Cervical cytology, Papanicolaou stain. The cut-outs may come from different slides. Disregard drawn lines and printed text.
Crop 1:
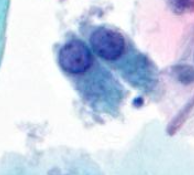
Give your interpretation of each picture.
Seen here: endocervical cell(s) (category: normal cellular component).
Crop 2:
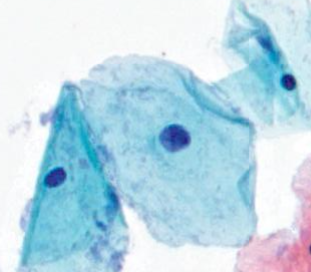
Seen here: intermediate squamous cell(s) (category: normal cellular component).
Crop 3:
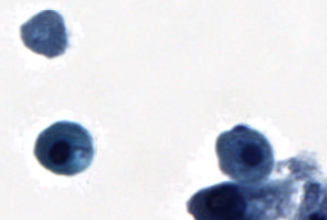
This shows parabasal cell(s).